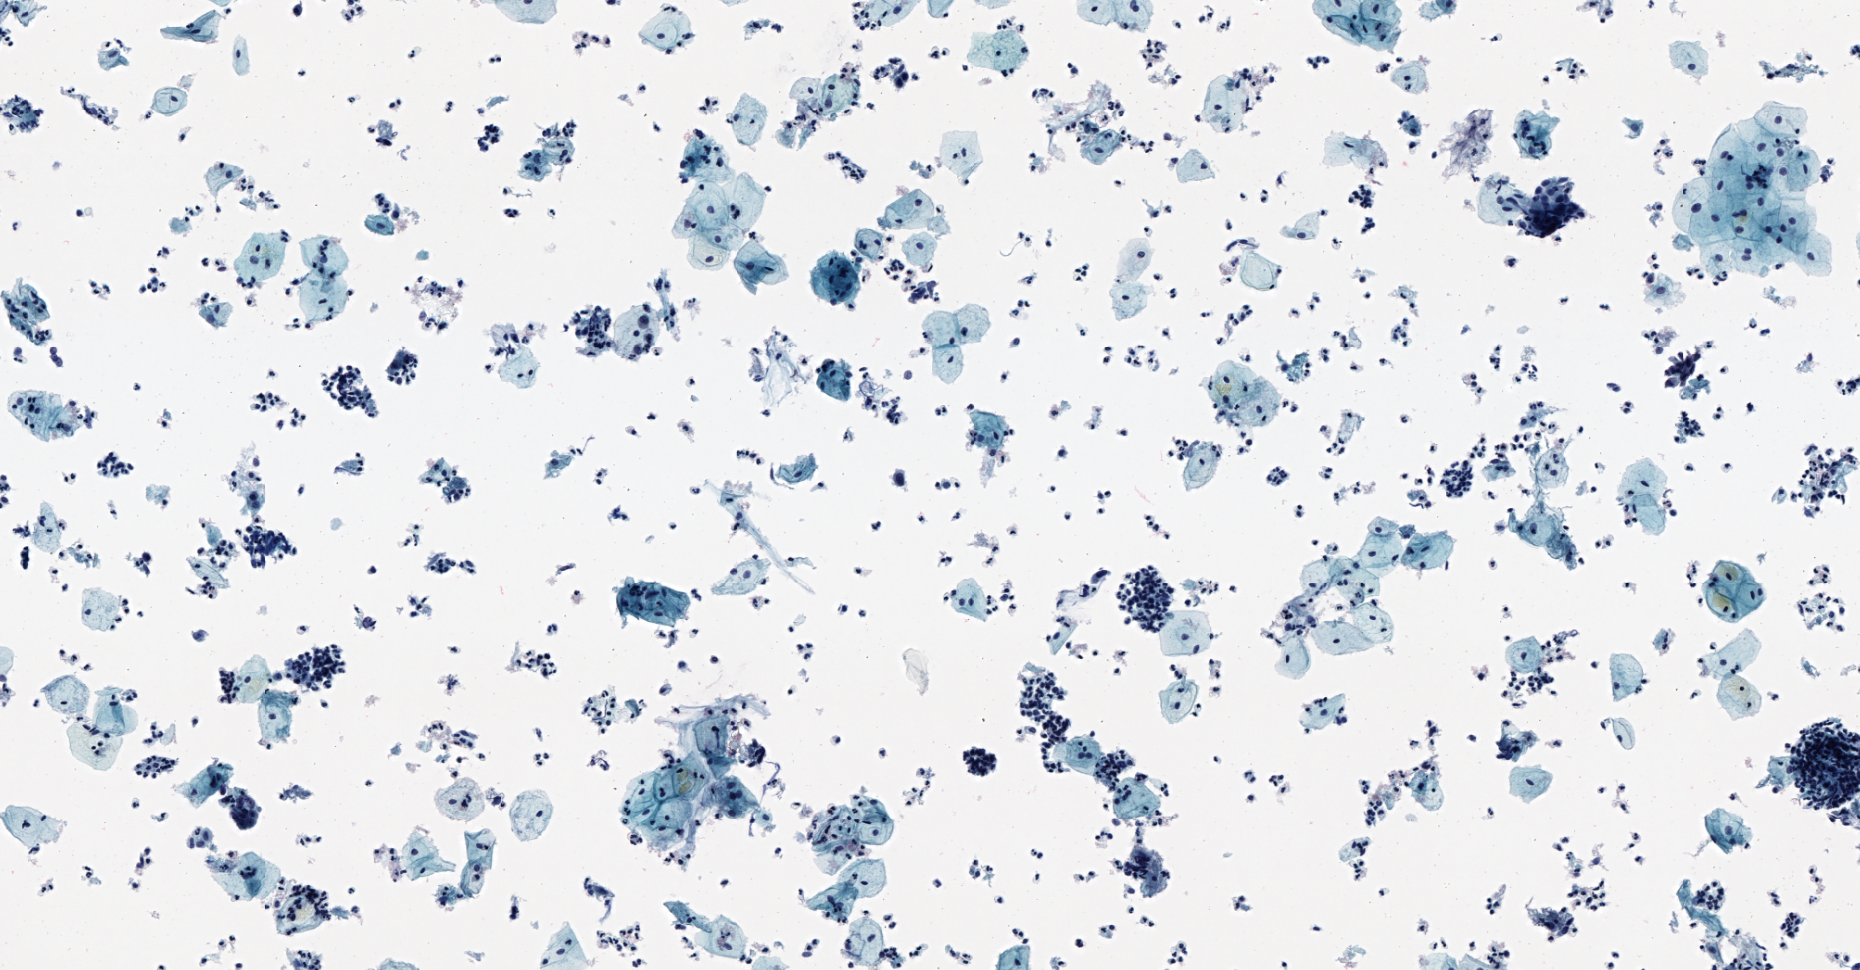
Gynecologic cytology (Pap test).
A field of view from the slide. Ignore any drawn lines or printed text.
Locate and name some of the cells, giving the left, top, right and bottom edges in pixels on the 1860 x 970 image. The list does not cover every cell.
Neutrophil(s) at left=211, top=380, right=341, bottom=432
Neutrophil(s) at left=786, top=608, right=856, bottom=697